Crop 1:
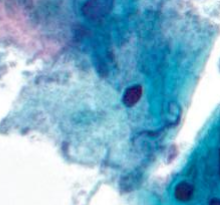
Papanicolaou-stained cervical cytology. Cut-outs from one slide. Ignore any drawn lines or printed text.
Finding: superficial squamous cell(s)
Category: normal cellular component
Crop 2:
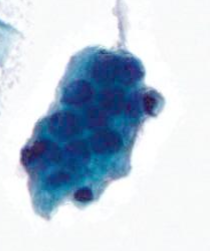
Finding: endocervical glandular cell(s)
Category: normal cellular component
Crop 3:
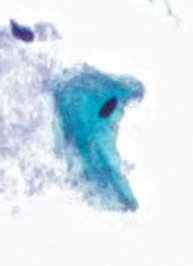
Finding: superficial squamous cell(s)
Category: normal cellular component
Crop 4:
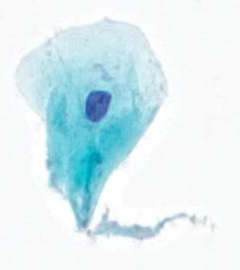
Finding: intermediate squamous cell(s)
Category: normal cellular component
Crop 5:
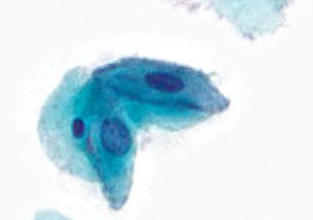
Finding: squamous metaplasia
Category: non-neoplastic finding
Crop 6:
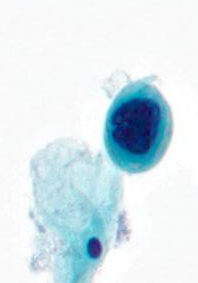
Finding: HSIL
Category: epithelial cell abnormality, squamous